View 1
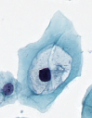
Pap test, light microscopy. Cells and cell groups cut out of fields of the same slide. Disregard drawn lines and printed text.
Seen here: LSIL (category: epithelial cell abnormality, squamous).
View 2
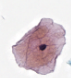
Superficial squamous cell(s). Category: normal cellular component.
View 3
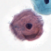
Read as superficial squamous cell(s).